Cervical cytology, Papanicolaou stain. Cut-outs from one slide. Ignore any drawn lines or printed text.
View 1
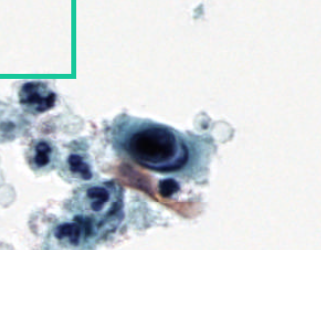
Finding: HSIL
Category: epithelial cell abnormality, squamous
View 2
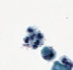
Finding: polymorphonuclear neutrophil(s)
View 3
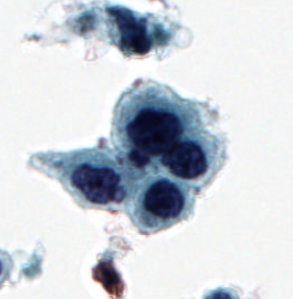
Finding: HSIL
Category: epithelial cell abnormality, squamous
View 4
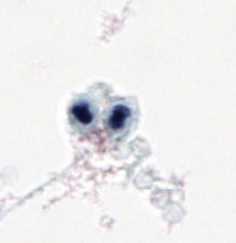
Finding: polymorphonuclear neutrophil(s)